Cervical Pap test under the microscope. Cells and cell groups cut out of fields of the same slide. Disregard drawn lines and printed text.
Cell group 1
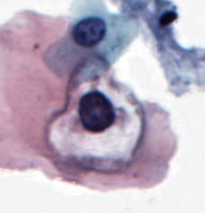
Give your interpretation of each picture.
Seen here: LSIL (category: epithelial cell abnormality, squamous).
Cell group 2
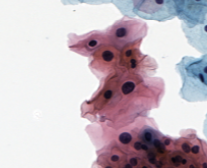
The finding here is ASC-US.
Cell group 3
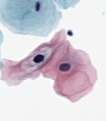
This shows ASC-US.
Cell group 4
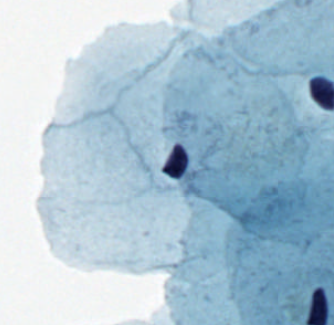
Read as intermediate squamous cell(s).
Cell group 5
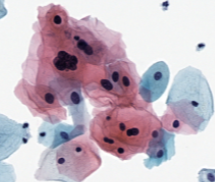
Read as ASC-US.